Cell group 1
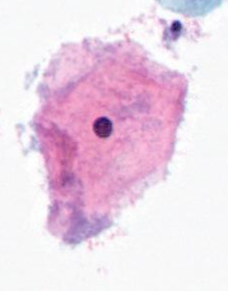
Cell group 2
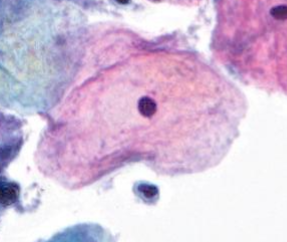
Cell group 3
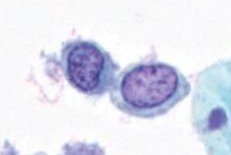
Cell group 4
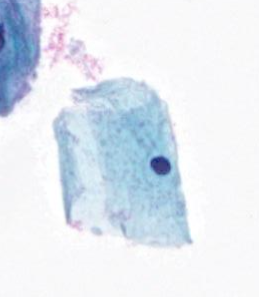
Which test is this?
Papanicolaou-stained cervical cytology.
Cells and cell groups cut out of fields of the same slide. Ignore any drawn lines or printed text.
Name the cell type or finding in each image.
Cell group 1: Gardnerella vaginalis
Cell group 2: superficial squamous cell(s)
Cell group 3: high-grade squamous intraepithelial lesion (HSIL)
Cell group 4: superficial squamous cell(s)